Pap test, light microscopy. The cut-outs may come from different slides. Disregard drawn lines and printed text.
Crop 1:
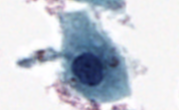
Seen here: squamous metaplasia (category: non-neoplastic finding).
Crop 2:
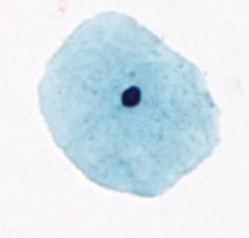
This shows superficial squamous cell(s).
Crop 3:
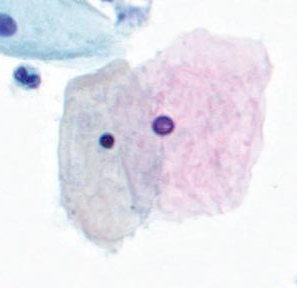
Interpretation: superficial squamous cell(s).
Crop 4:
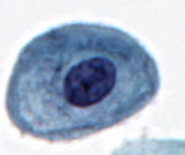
The finding here is parabasal cell(s).
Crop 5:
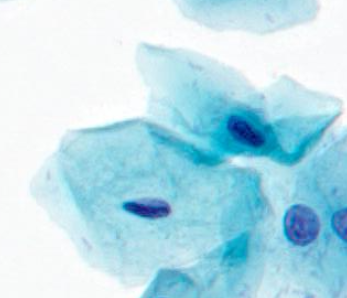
Seen here: superficial squamous cell(s) (category: normal cellular component).
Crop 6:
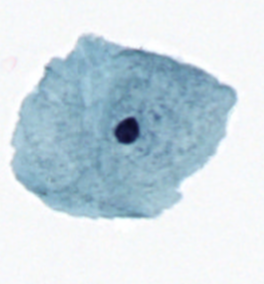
Interpretation: superficial squamous cell(s).